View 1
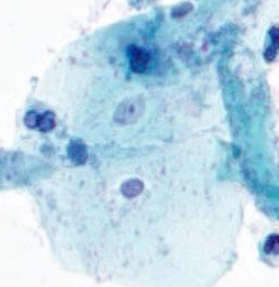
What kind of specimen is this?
Papanicolaou-stained cervical cytology.
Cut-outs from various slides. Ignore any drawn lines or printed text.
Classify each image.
Seen here: Gardnerella vaginalis (category: organism).
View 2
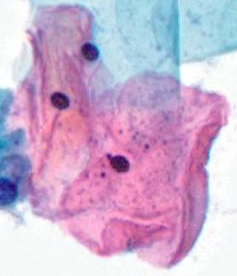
The finding here is superficial squamous cell(s).
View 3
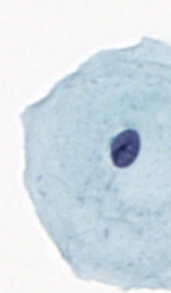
Seen here: intermediate squamous cell(s) (category: normal cellular component).
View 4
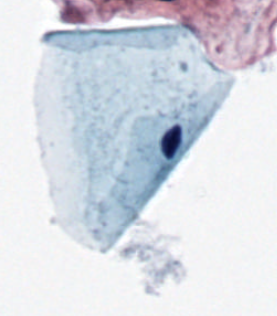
The finding here is superficial squamous cell(s).
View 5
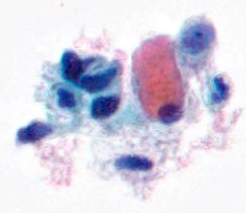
HSIL.
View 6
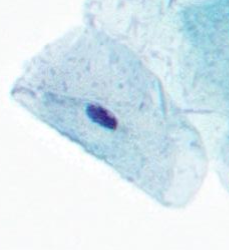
Interpretation: ASC-US.
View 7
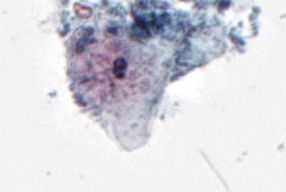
The finding here is superficial squamous cell(s).
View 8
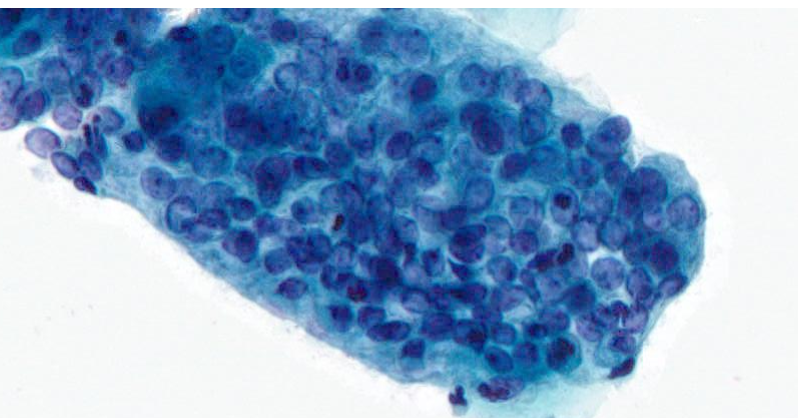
The finding here is endometrial cells.